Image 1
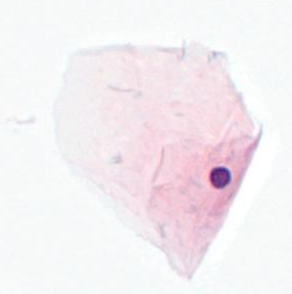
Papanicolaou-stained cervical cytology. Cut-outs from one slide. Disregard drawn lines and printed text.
Interpretation: superficial squamous cell(s).
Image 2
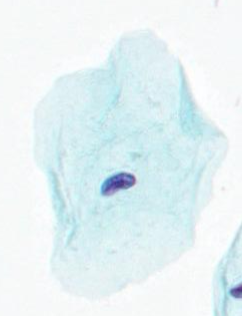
Intermediate squamous cell(s).
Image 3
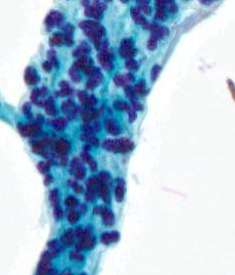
This shows neutrophil(s).
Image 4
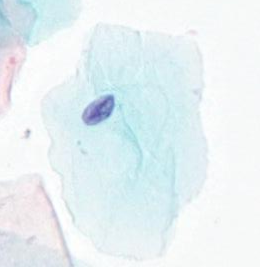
Read as intermediate squamous cell(s).
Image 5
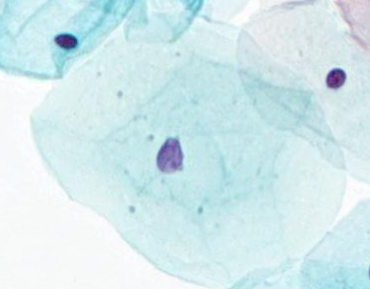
This shows intermediate squamous cell(s).
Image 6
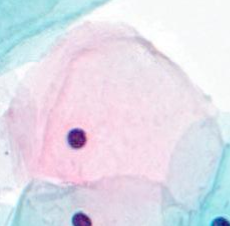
Seen here: superficial squamous cell(s) (category: normal cellular component).